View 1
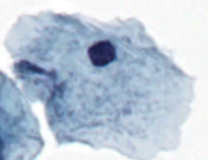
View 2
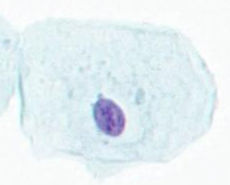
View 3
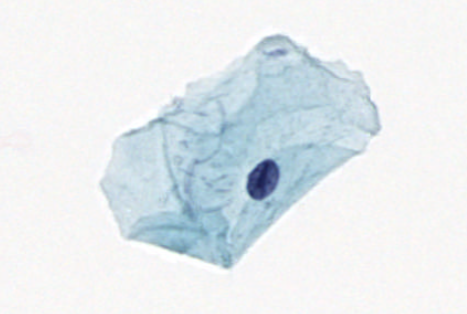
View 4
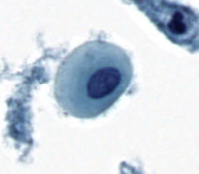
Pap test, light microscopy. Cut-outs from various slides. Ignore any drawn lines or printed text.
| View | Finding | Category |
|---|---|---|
| 1 | intermediate squamous cell(s) | normal cellular component |
| 2 | intermediate squamous cell(s) | normal cellular component |
| 3 | intermediate squamous cell(s) | normal cellular component |
| 4 | parabasal cell(s) | normal cellular component |